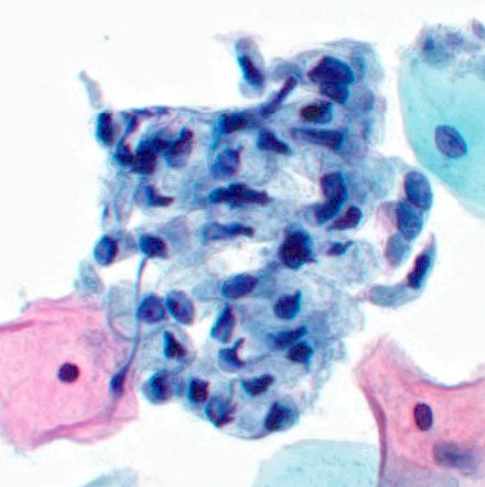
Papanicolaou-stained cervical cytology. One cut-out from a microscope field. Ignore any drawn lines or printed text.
Read as endocervical cell(s).